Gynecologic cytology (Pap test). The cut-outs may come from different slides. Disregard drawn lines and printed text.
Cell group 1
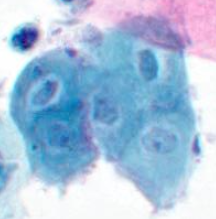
LSIL. Category: epithelial cell abnormality, squamous.
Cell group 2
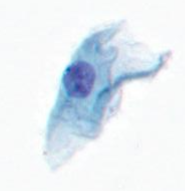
Intermediate squamous cell(s).
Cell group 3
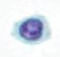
Polymorphonuclear neutrophil(s).